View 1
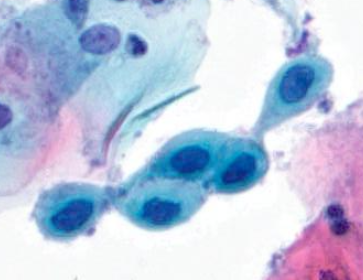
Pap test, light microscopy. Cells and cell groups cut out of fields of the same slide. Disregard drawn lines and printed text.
{"finding": "ASC-H", "category": "epithelial cell abnormality, squamous"}
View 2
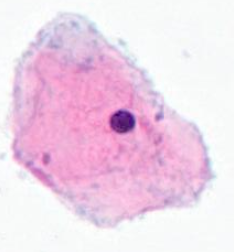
{"finding": "superficial squamous cell(s)", "category": "normal cellular component"}